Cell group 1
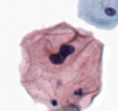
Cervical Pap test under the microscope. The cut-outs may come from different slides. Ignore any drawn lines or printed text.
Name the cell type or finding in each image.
This shows low-grade squamous intraepithelial lesion (LSIL).
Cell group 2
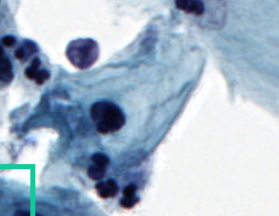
This shows intermediate squamous cell(s).
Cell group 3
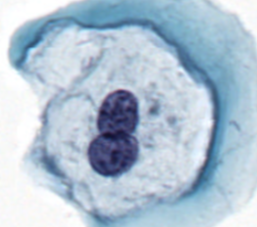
Interpretation: low-grade squamous intraepithelial lesion (LSIL).
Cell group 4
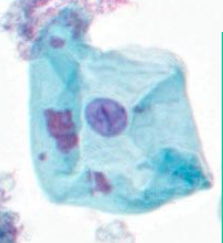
Intermediate squamous cell(s).
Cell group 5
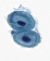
Low-grade squamous intraepithelial lesion (LSIL). Category: epithelial cell abnormality, squamous.